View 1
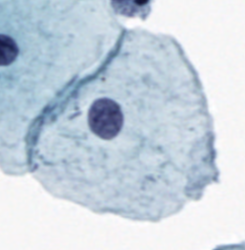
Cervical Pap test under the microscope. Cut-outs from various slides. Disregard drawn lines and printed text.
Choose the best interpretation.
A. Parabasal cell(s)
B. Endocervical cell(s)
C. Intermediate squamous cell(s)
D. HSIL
C. Intermediate squamous cell(s)
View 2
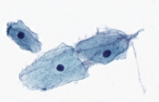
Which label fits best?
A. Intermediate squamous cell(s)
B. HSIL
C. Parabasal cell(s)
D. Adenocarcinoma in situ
A. Intermediate squamous cell(s)